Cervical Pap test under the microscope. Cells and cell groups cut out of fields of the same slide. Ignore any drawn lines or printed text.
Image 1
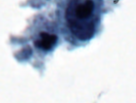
Interpretation: polymorphonuclear neutrophil(s).
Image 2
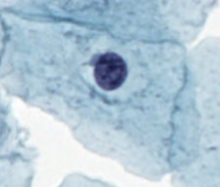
This shows intermediate squamous cell(s).